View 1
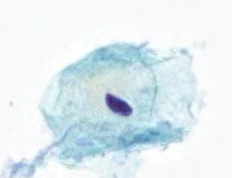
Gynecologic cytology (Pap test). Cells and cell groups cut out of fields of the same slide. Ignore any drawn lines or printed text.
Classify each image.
The finding here is superficial squamous cell(s).
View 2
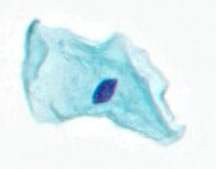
Read as superficial squamous cell(s).